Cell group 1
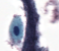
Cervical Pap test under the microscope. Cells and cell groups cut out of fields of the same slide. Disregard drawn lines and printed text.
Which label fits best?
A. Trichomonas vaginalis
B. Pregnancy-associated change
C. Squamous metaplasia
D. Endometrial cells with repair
C. Squamous metaplasia
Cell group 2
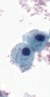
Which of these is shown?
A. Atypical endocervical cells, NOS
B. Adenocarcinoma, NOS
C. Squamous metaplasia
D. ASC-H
C. Squamous metaplasia